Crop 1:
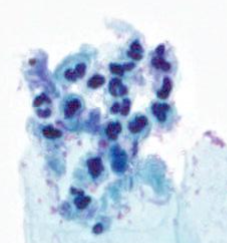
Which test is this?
Papanicolaou-stained cervical cytology.
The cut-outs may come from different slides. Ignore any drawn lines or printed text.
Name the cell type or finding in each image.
Read as polymorphonuclear neutrophil(s).
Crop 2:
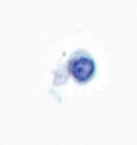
This shows histiocyte(s).
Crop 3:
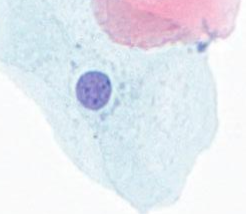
This shows intermediate squamous cell(s).
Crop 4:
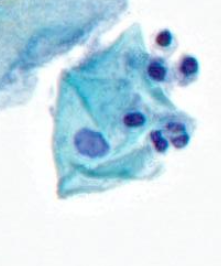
The finding here is intermediate squamous cell(s).